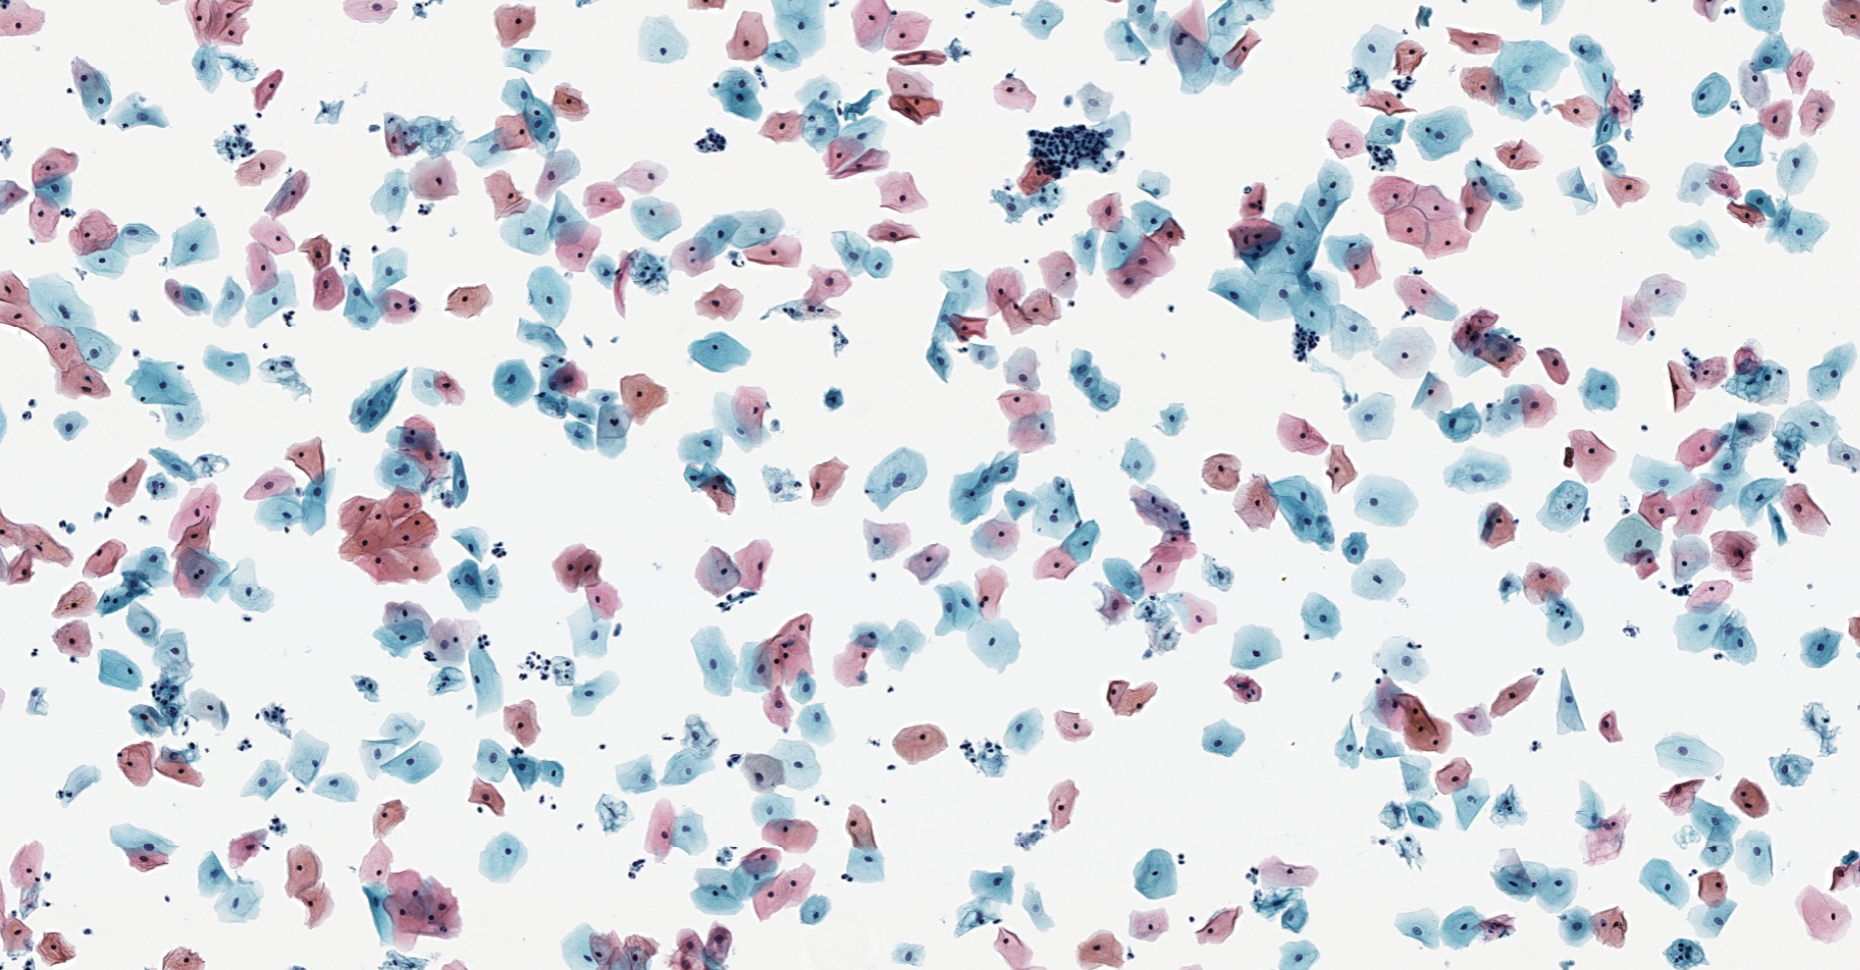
Cervical cytology, Papanicolaou stain.
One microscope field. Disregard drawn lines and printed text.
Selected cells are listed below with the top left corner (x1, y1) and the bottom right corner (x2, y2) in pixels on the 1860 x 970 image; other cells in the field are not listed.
1. Intermediate squamous cell(s): x1=803, y1=407, x2=975, y2=559